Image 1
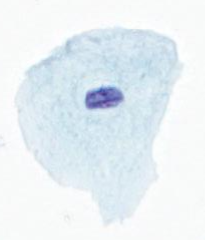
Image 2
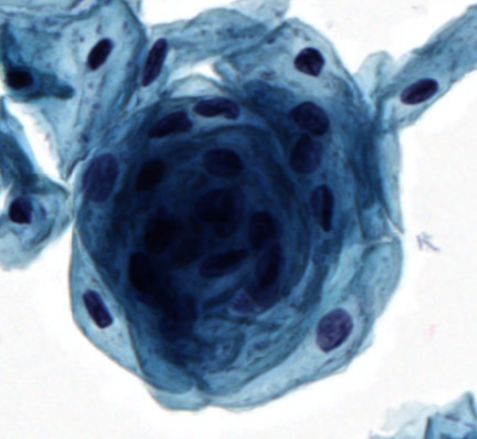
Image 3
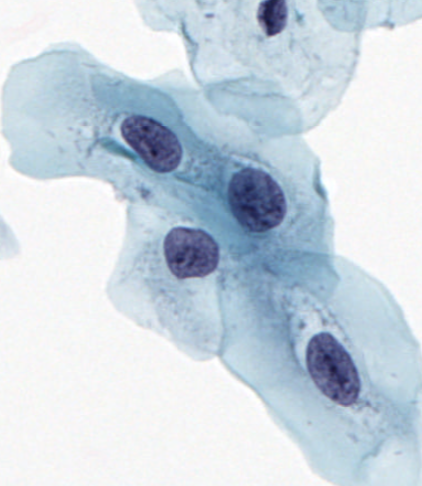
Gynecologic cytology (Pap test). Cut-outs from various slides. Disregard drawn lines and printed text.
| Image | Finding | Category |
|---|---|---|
| 1 | intermediate squamous cell(s) | normal cellular component |
| 2 | intermediate squamous cell(s) | normal cellular component |
| 3 | atypical squamous cells of undetermined significance (ASC-US) | epithelial cell abnormality, squamous |